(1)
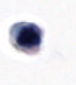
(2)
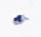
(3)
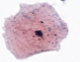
Cervical Pap test under the microscope.
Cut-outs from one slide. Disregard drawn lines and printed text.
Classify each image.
Image 1: polymorphonuclear neutrophil(s)
Image 2: polymorphonuclear neutrophil(s)
Image 3: superficial squamous cell(s)